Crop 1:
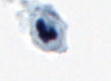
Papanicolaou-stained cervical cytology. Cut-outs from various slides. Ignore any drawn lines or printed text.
Interpretation: polymorphonuclear neutrophil(s).
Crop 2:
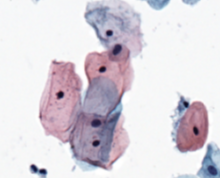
Seen here: superficial squamous cell(s) (category: normal cellular component).
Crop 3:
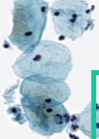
The finding here is intermediate squamous cell(s).
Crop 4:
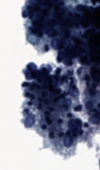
The finding here is endometrial cells.